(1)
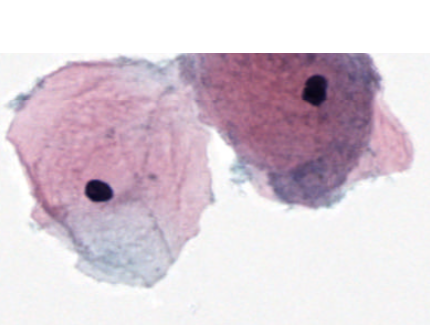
Pap test, light microscopy.
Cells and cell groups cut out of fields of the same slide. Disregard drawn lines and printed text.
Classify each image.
The finding here is superficial squamous cell(s).
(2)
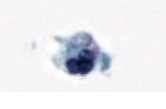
This shows polymorphonuclear neutrophil(s).
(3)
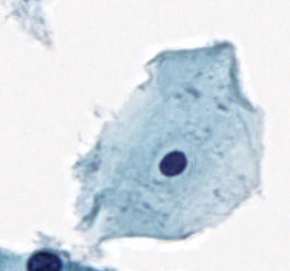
The finding here is intermediate squamous cell(s).
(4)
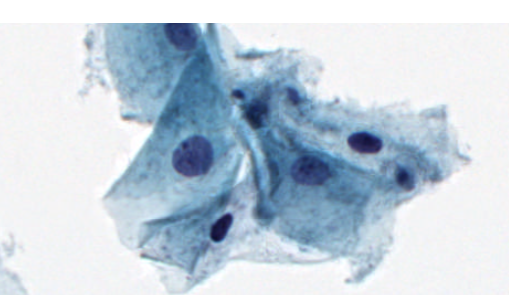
Read as intermediate squamous cell(s).
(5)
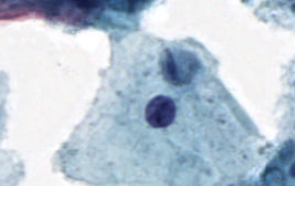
The finding here is intermediate squamous cell(s).
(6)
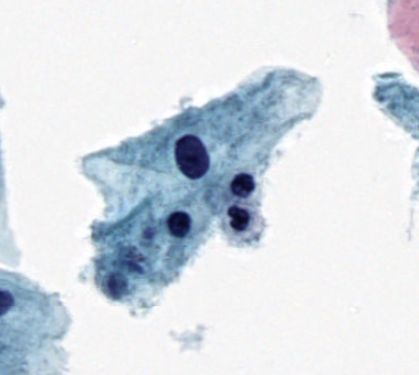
Seen here: shift in flora suggestive of bacterial vaginosis (category: organism).
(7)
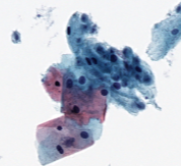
This shows shift in flora suggestive of bacterial vaginosis.
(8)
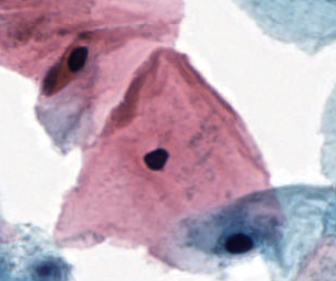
Superficial squamous cell(s).